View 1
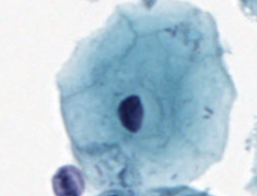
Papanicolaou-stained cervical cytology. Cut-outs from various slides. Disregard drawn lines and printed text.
This shows intermediate squamous cell(s).
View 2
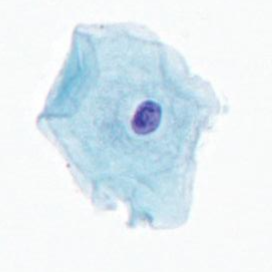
Interpretation: intermediate squamous cell(s).
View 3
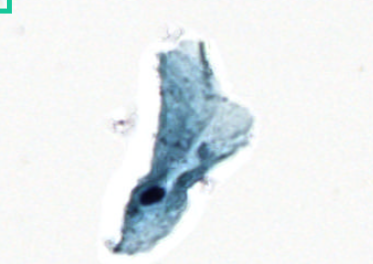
Superficial squamous cell(s). Category: normal cellular component.
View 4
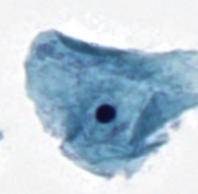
Seen here: superficial squamous cell(s) (category: normal cellular component).
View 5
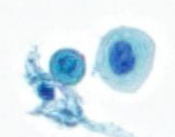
Parabasal cell(s).
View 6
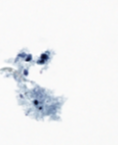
Polymorphonuclear neutrophil(s).